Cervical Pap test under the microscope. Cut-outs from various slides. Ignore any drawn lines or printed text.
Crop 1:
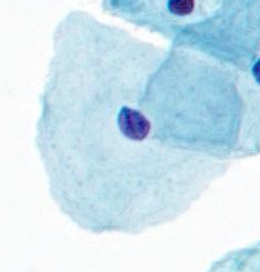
The finding here is intermediate squamous cell(s).
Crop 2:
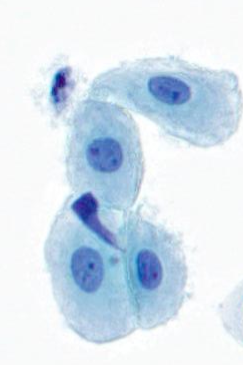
Read as squamous metaplasia.
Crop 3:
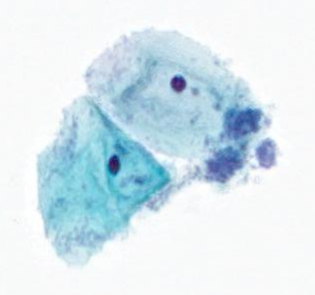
Seen here: superficial squamous cell(s) (category: normal cellular component).
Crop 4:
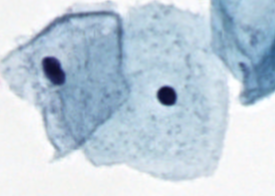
Seen here: superficial squamous cell(s) (category: normal cellular component).
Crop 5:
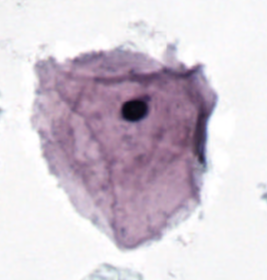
This shows superficial squamous cell(s).
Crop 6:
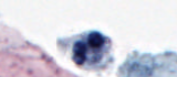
Interpretation: neutrophil(s).